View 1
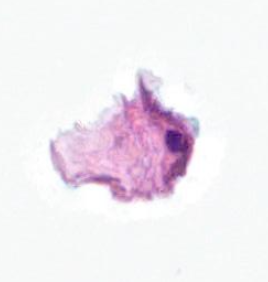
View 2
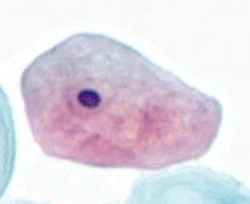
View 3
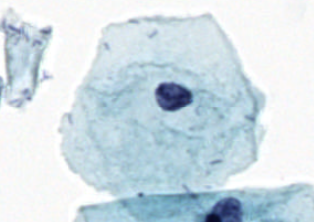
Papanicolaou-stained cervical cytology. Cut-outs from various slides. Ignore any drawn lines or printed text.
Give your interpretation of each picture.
View 1: superficial squamous cell(s)
View 2: superficial squamous cell(s)
View 3: intermediate squamous cell(s)